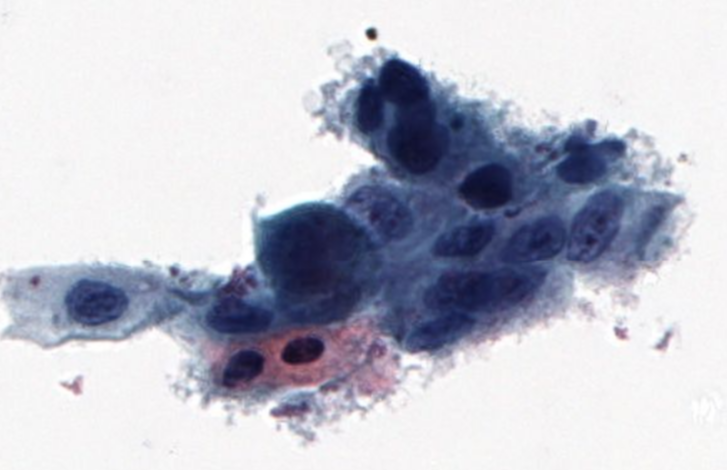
Papanicolaou-stained cervical cytology.
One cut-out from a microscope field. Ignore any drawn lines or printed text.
Interpretation: squamous cell carcinoma.